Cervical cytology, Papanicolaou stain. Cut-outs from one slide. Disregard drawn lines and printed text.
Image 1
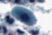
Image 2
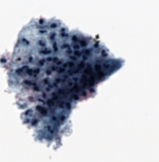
Image 1: parabasal cell(s)
Image 2: polymorphonuclear neutrophil(s)